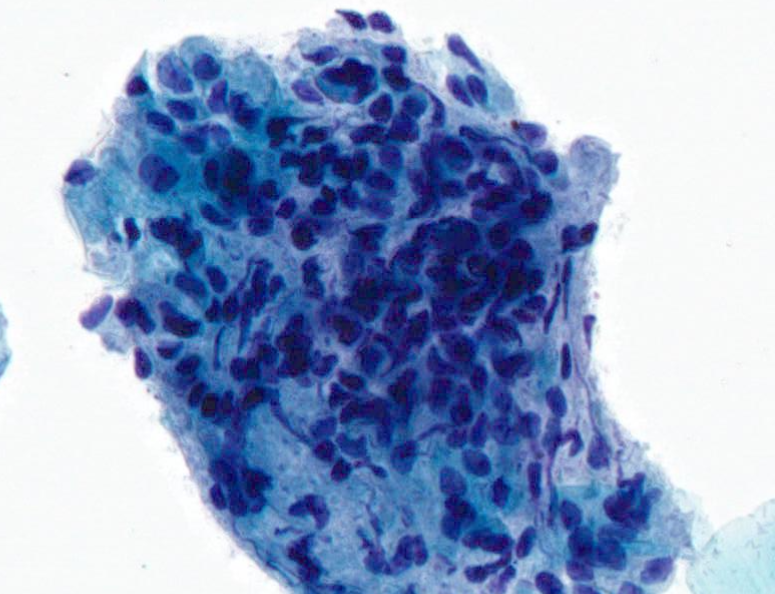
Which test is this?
Gynecologic cytology (Pap test).
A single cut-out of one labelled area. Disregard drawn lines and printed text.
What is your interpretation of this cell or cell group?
Seen here: endocervical cells with repair (category: non-neoplastic finding).